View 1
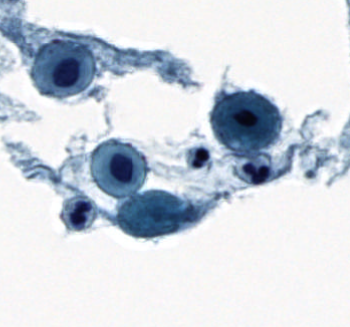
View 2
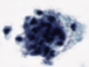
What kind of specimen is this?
Pap test, light microscopy.
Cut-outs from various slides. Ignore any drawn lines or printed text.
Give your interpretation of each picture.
View 1: parabasal cell(s)
View 2: atypical endocervical cells, not otherwise specified